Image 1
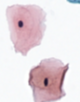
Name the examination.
Papanicolaou-stained cervical cytology.
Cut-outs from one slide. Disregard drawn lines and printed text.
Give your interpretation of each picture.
Read as superficial squamous cell(s).
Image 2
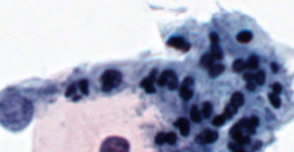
Read as polymorphonuclear neutrophil(s).
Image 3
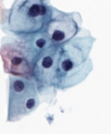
Seen here: atypical squamous cells of undetermined significance (ASC-US) (category: epithelial cell abnormality, squamous).
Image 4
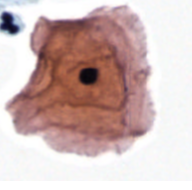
The finding here is superficial squamous cell(s).